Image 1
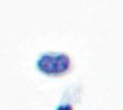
Cervical Pap test under the microscope.
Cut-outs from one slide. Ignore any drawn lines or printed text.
{"finding": "histiocyte(s)"}
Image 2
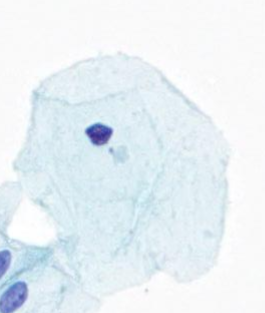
{"finding": "superficial squamous cell(s)", "category": "normal cellular component"}
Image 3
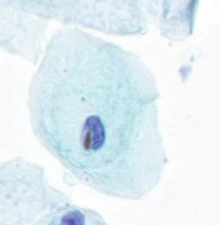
{"finding": "intermediate squamous cell(s)", "category": "normal cellular component"}